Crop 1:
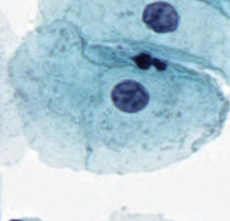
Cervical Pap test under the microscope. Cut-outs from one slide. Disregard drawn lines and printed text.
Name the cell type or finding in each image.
Intermediate squamous cell(s).
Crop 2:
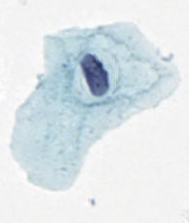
Seen here: intermediate squamous cell(s) (category: normal cellular component).
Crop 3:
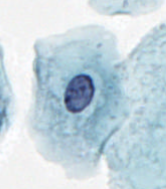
Seen here: intermediate squamous cell(s) (category: normal cellular component).
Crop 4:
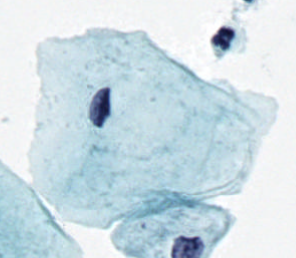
Read as intermediate squamous cell(s).
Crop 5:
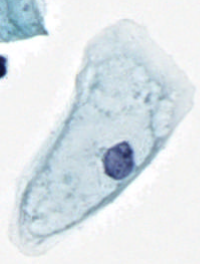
Intermediate squamous cell(s). Category: normal cellular component.
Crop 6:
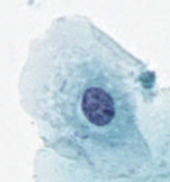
Interpretation: intermediate squamous cell(s).